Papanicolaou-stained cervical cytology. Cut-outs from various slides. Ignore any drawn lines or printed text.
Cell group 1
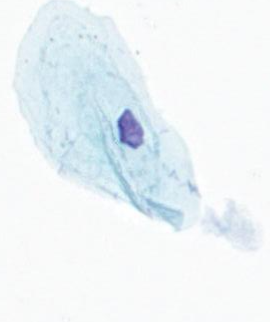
Finding: intermediate squamous cell(s)
Category: normal cellular component
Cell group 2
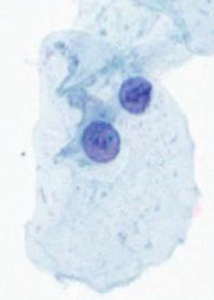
Finding: intermediate squamous cell(s)
Category: normal cellular component
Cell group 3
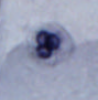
Finding: polymorphonuclear neutrophil(s)
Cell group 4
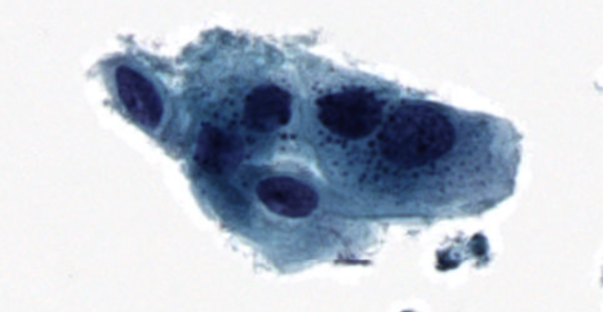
Finding: LSIL
Category: epithelial cell abnormality, squamous